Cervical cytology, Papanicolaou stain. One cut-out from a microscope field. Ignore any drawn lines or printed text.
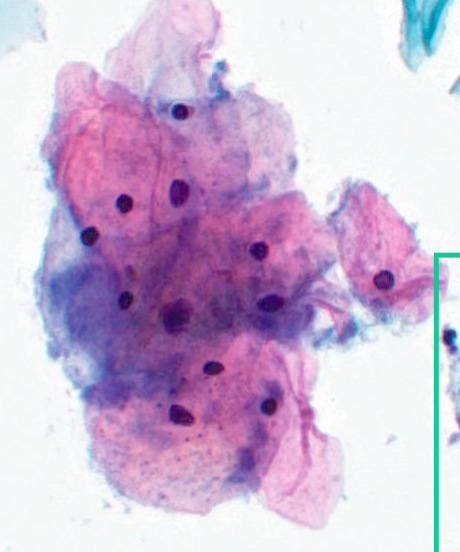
This shows superficial squamous cell(s).